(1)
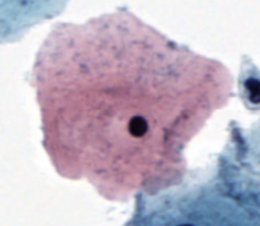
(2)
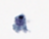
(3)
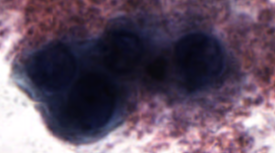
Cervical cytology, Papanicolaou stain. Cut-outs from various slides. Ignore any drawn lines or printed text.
{"image_1": "superficial squamous cell(s)", "image_2": "Trichomonas vaginalis", "image_3": "squamous cell carcinoma"}